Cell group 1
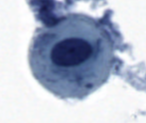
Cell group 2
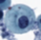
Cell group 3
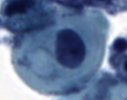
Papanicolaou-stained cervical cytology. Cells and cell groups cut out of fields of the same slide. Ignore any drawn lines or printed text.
{"cell_group_1": "parabasal cell(s)", "cell_group_2": "squamous cell(s) with repair", "cell_group_3": "parabasal cell(s)"}